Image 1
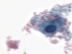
Gynecologic cytology (Pap test).
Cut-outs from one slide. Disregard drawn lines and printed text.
Seen here: squamous metaplasia (category: non-neoplastic finding).
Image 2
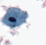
Seen here: squamous metaplasia (category: non-neoplastic finding).
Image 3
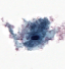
Interpretation: squamous metaplasia.
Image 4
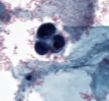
Interpretation: endocervical adenocarcinoma.
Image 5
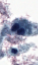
Interpretation: squamous metaplasia.